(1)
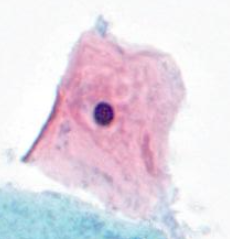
Cervical Pap test under the microscope.
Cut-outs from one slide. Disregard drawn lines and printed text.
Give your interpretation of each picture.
The finding here is superficial squamous cell(s).
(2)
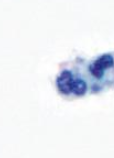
Read as neutrophil(s).
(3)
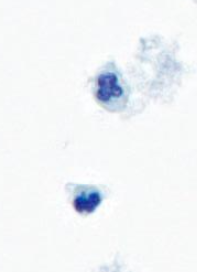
Neutrophil(s).
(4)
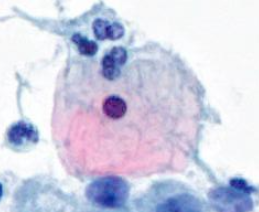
Read as superficial squamous cell(s).
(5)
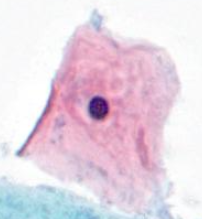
Superficial squamous cell(s). Category: normal cellular component.
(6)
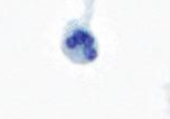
This shows neutrophil(s).